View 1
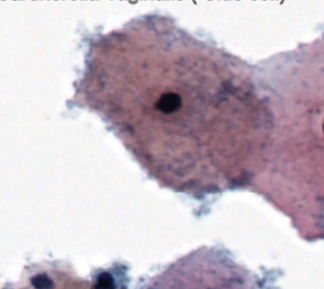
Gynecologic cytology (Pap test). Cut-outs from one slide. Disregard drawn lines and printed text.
{"finding": "Gardnerella vaginalis", "category": "organism"}
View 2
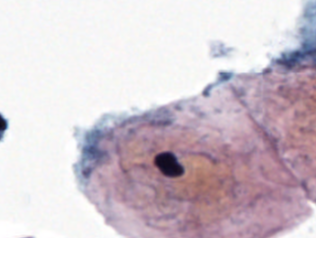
{"finding": "superficial squamous cell(s)", "category": "normal cellular component"}
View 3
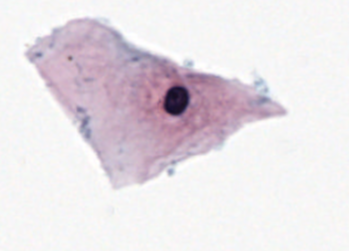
{"finding": "superficial squamous cell(s)", "category": "normal cellular component"}